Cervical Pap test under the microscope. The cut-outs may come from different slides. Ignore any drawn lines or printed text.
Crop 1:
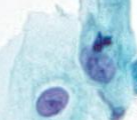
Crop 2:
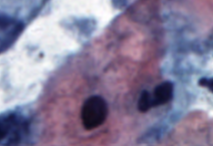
Crop 1: intermediate squamous cell(s)
Crop 2: superficial squamous cell(s)